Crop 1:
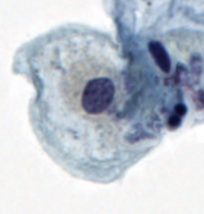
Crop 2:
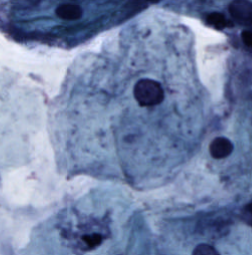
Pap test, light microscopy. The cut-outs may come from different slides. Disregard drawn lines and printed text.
Crop 1: parabasal cell(s)
Crop 2: shift in flora suggestive of bacterial vaginosis